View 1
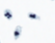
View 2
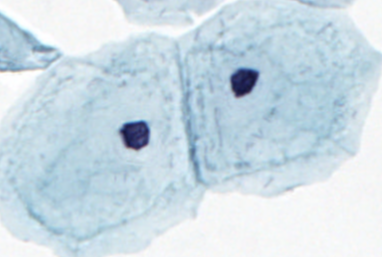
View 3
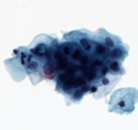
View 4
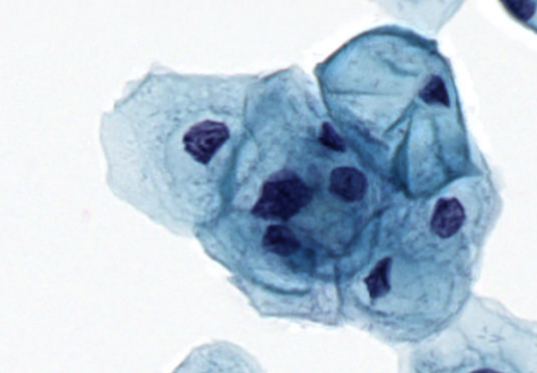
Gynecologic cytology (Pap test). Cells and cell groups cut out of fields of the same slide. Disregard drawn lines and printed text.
View 1: polymorphonuclear neutrophil(s)
View 2: superficial squamous cell(s)
View 3: ASC-US
View 4: intermediate squamous cell(s)